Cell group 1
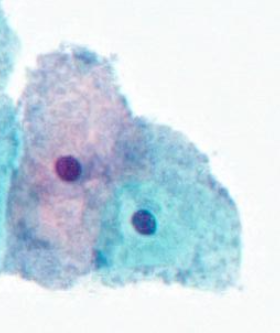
Papanicolaou-stained cervical cytology.
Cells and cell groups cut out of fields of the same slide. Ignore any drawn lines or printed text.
{"finding": "Gardnerella vaginalis", "category": "organism"}
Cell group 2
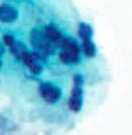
{"finding": "neutrophil(s)"}
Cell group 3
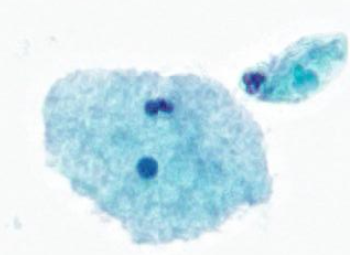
{"finding": "Gardnerella vaginalis", "category": "organism"}
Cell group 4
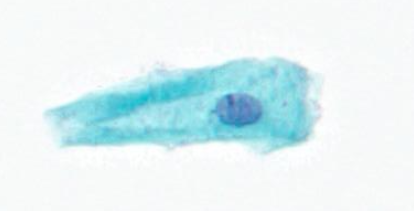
{"finding": "intermediate squamous cell(s)", "category": "normal cellular component"}
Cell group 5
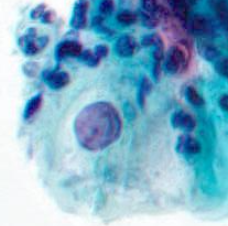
{"finding": "LSIL", "category": "epithelial cell abnormality, squamous"}